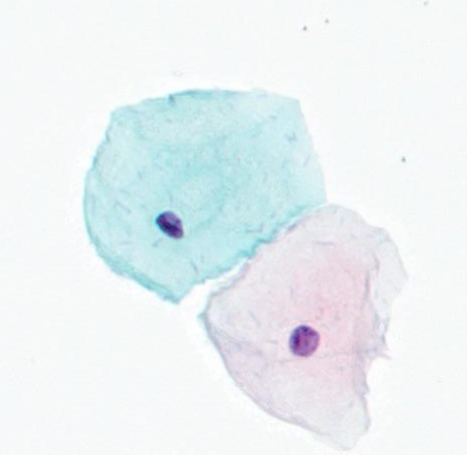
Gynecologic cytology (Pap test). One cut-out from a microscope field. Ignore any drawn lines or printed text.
Superficial squamous cell(s).